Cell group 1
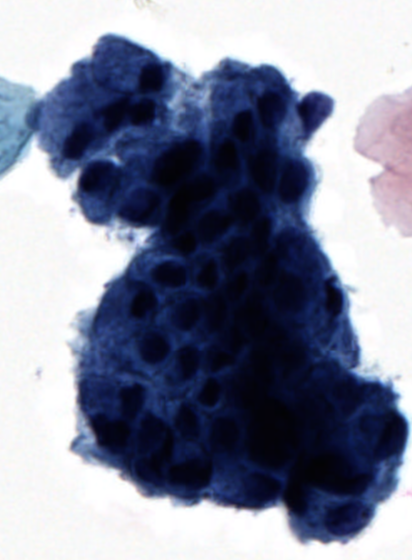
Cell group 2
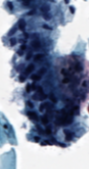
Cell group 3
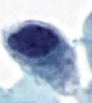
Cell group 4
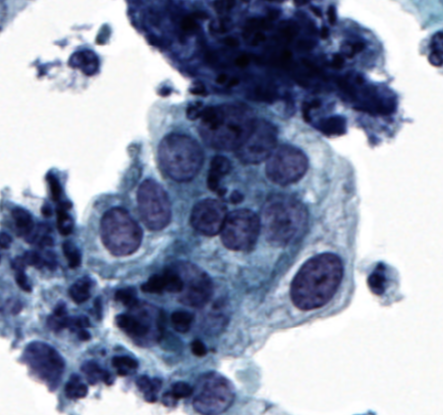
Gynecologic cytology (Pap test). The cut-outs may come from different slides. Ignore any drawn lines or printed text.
{"cell_group_1": "endocervical cell(s)", "cell_group_2": "endocervical cell(s)", "cell_group_3": "HSIL", "cell_group_4": "ASC-H"}